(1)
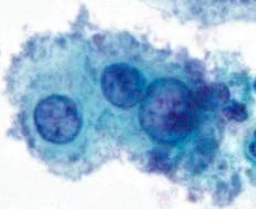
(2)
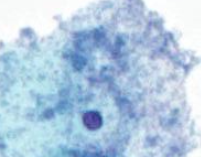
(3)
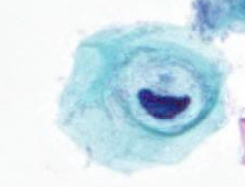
Papanicolaou-stained cervical cytology.
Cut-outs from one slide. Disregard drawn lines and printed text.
Image 1: low-grade squamous intraepithelial lesion (LSIL)
Image 2: Gardnerella vaginalis
Image 3: low-grade squamous intraepithelial lesion (LSIL)